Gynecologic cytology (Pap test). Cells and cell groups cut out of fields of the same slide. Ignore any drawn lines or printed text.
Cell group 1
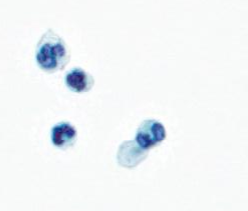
Neutrophil(s).
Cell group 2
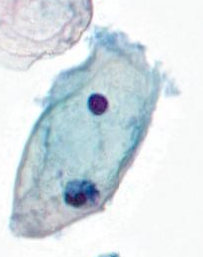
Read as superficial squamous cell(s).
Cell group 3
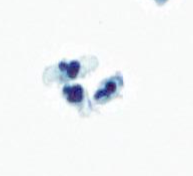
Interpretation: neutrophil(s).
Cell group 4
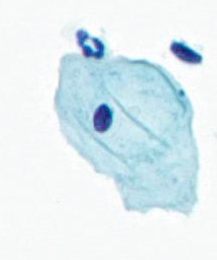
This shows superficial squamous cell(s).
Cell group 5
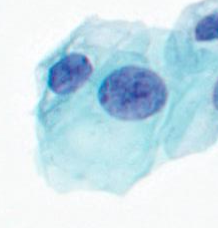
Interpretation: ASC-US.